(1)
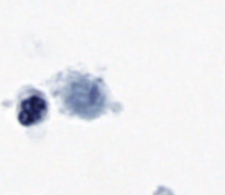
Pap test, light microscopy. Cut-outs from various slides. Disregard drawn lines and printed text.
This shows Trichomonas vaginalis.
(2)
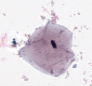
Read as superficial squamous cell(s).
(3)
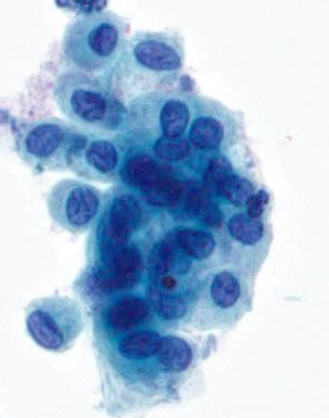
Read as HSIL.
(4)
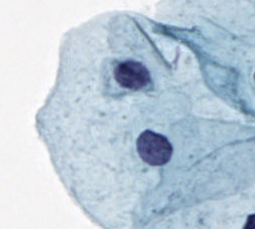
Seen here: intermediate squamous cell(s) (category: normal cellular component).
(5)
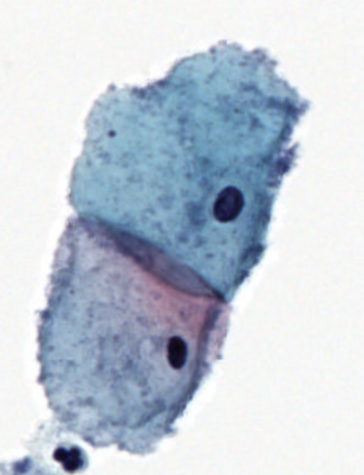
Interpretation: intermediate squamous cell(s).